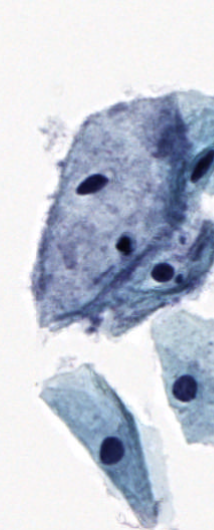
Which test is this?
Pap test, light microscopy.
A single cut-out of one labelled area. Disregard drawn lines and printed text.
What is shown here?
The finding here is shift in flora suggestive of bacterial vaginosis.